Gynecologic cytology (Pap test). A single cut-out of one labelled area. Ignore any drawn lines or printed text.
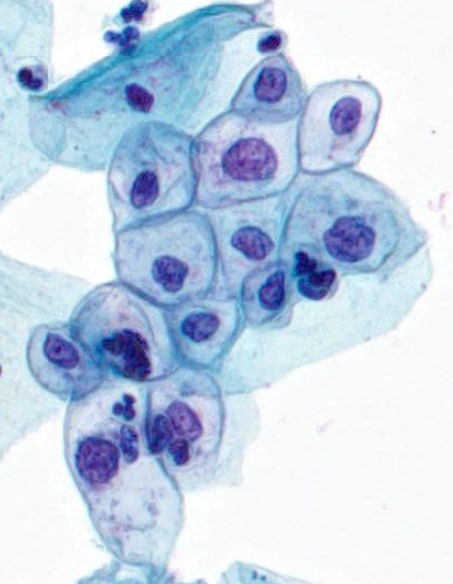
LSIL.